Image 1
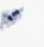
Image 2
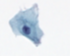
Cervical Pap test under the microscope.
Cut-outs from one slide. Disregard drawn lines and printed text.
{"image_1": "neutrophil(s)", "image_2": "intermediate squamous cell(s)"}